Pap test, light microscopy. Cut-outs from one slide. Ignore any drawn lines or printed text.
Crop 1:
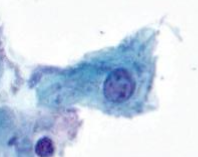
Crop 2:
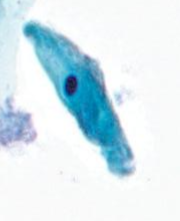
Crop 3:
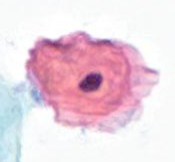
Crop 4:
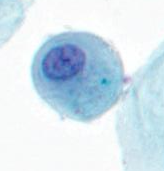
Crop 1: intermediate squamous cell(s)
Crop 2: superficial squamous cell(s)
Crop 3: superficial squamous cell(s)
Crop 4: parabasal cell(s)